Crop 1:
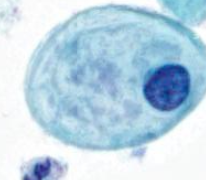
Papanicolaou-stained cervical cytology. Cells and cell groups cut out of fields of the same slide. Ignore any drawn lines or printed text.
LSIL. Category: epithelial cell abnormality, squamous.
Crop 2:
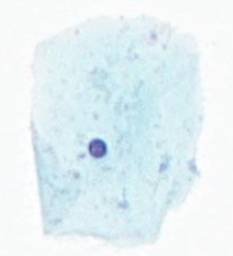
Superficial squamous cell(s).
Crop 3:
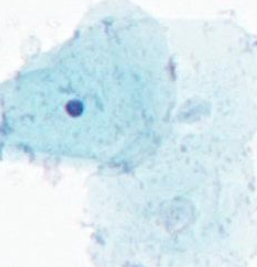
Interpretation: superficial squamous cell(s).
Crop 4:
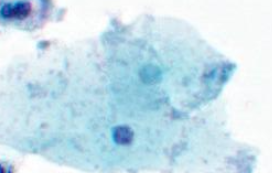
Superficial squamous cell(s).
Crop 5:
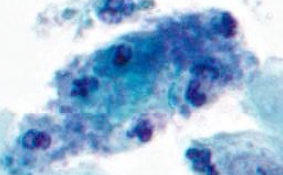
Gardnerella vaginalis (shift in flora suggestive of bacterial vaginosis). Category: organism.